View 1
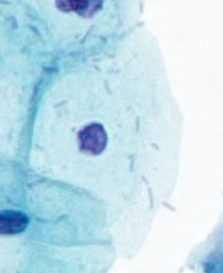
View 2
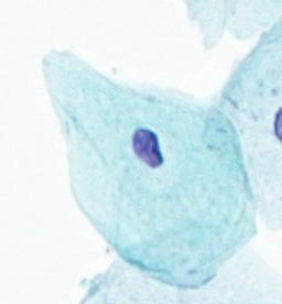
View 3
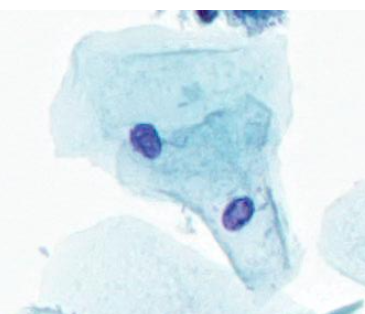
Gynecologic cytology (Pap test).
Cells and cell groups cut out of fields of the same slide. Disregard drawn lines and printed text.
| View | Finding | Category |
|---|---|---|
| 1 | superficial squamous cell(s) | normal cellular component |
| 2 | superficial squamous cell(s) | normal cellular component |
| 3 | superficial squamous cell(s) | normal cellular component |